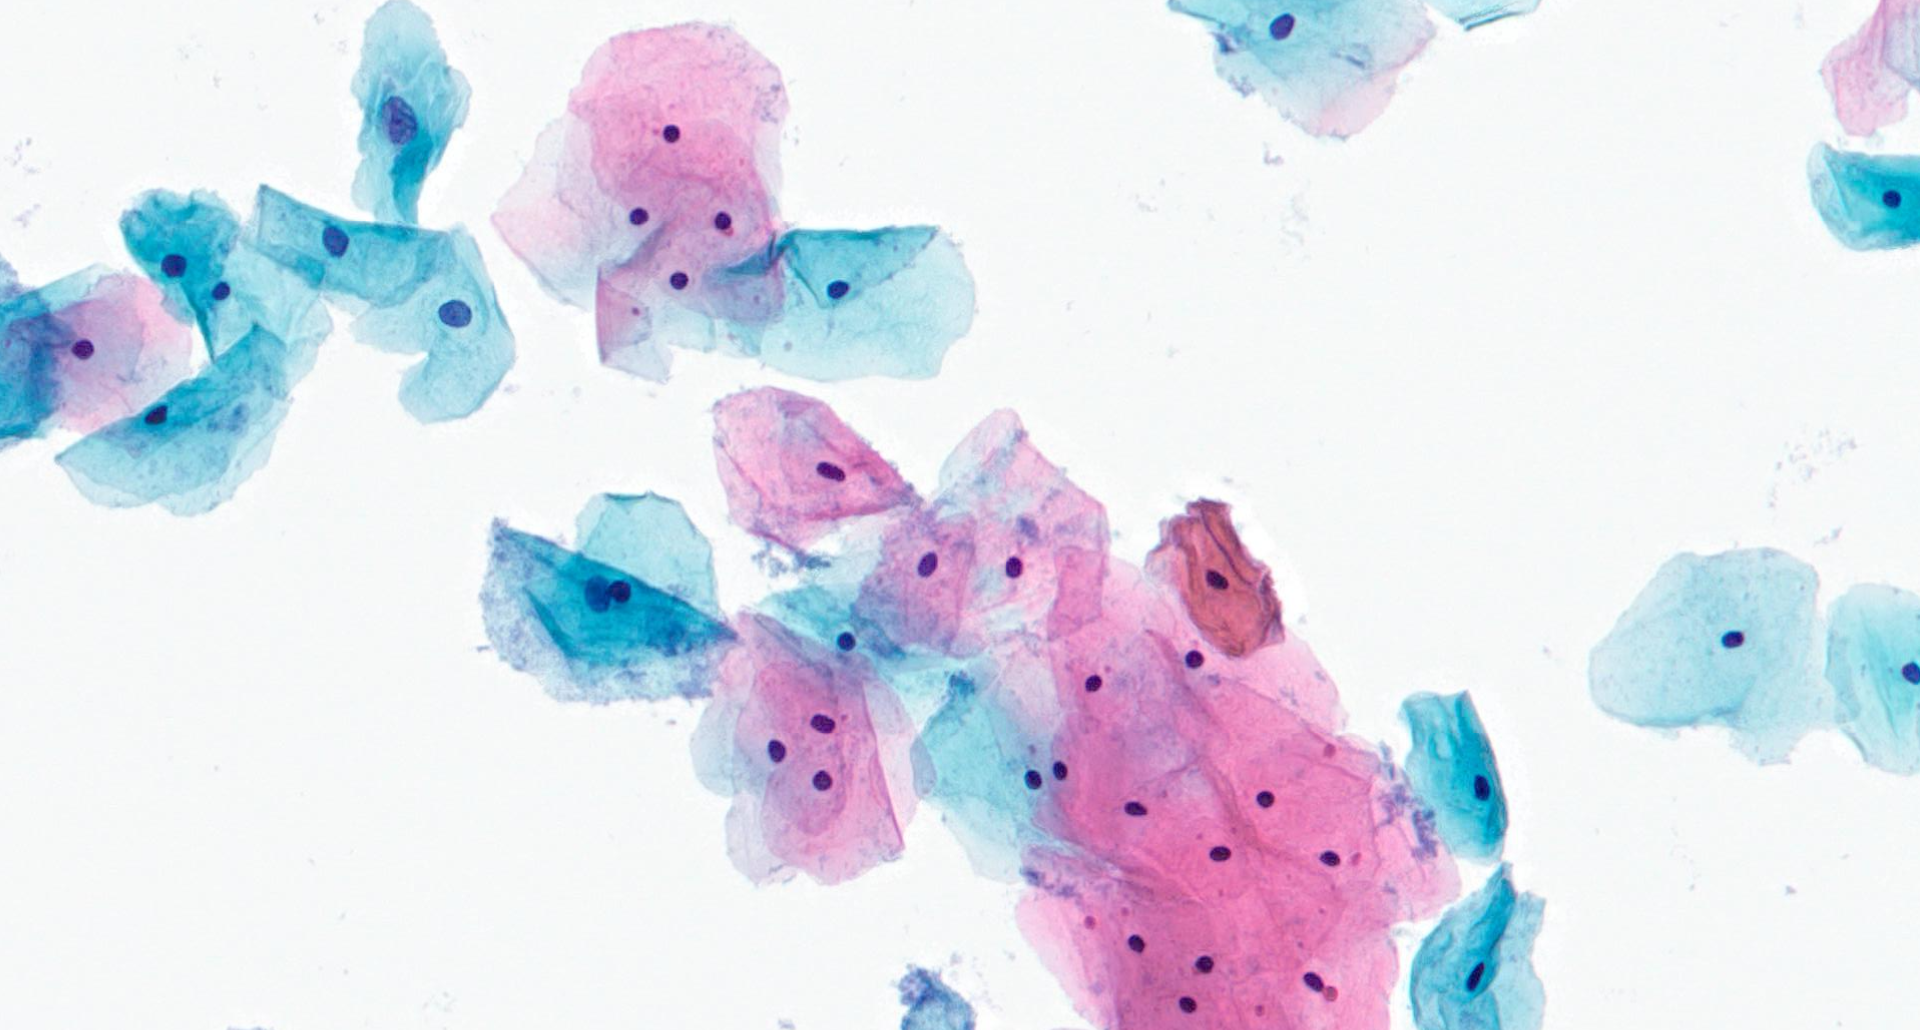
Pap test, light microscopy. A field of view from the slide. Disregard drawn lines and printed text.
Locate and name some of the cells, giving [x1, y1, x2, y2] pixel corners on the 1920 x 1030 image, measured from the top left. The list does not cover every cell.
Intermediate squamous cell(s) at [192, 8, 550, 433]
Intermediate squamous cell(s) at [460, 453, 751, 728]
Superficial squamous cell(s) at [489, 6, 1013, 397]
Superficial squamous cell(s) at [683, 381, 1584, 1028]
Superficial squamous cell(s) at [1590, 509, 1845, 769]